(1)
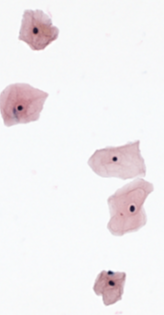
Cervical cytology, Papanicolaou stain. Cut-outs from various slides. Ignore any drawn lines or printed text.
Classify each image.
Superficial squamous cell(s).
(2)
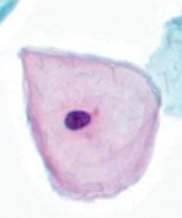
Seen here: superficial squamous cell(s) (category: normal cellular component).
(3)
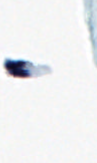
Polymorphonuclear neutrophil(s).
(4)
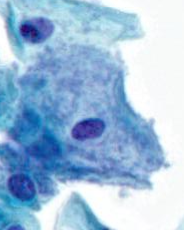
This shows shift in flora suggestive of bacterial vaginosis.
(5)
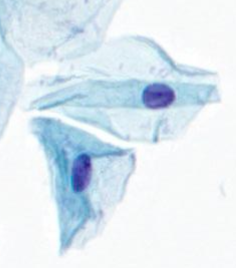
Interpretation: LSIL.
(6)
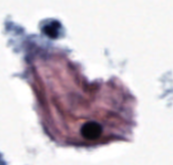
Interpretation: superficial squamous cell(s).